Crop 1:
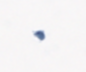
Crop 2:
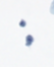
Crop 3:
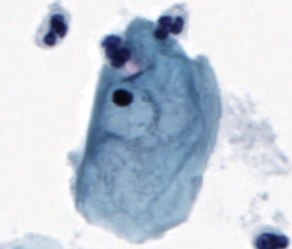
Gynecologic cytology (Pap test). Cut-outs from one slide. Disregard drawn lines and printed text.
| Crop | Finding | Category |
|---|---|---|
| 1 | Trichomonas vaginalis | organism |
| 2 | Trichomonas vaginalis | organism |
| 3 | superficial squamous cell(s) | normal cellular component |